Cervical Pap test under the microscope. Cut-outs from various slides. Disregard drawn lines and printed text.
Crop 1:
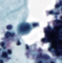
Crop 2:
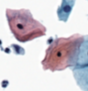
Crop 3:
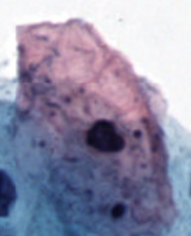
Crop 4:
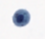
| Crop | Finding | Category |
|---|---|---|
| 1 | squamous metaplasia | non-neoplastic finding |
| 2 | superficial squamous cell(s) | normal cellular component |
| 3 | superficial squamous cell(s) | normal cellular component |
| 4 | parabasal cell(s) | normal cellular component |